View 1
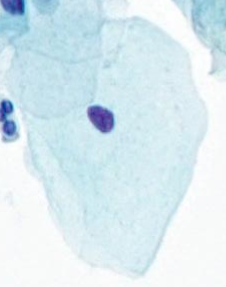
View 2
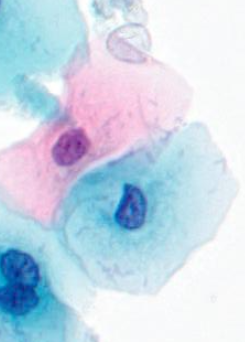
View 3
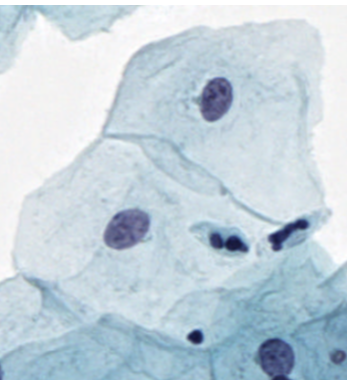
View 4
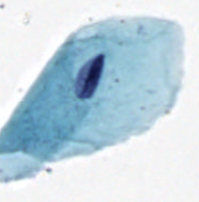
Papanicolaou-stained cervical cytology.
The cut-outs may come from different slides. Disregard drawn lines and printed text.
View 1: superficial squamous cell(s)
View 2: intermediate squamous cell(s)
View 3: intermediate squamous cell(s)
View 4: intermediate squamous cell(s)